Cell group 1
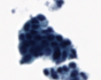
Gynecologic cytology (Pap test).
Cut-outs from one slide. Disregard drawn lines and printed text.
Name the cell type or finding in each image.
Endocervical cell(s). Category: normal cellular component.
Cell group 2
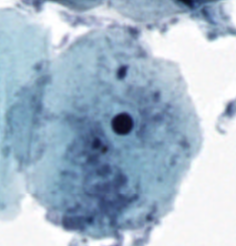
Superficial squamous cell(s). Category: normal cellular component.
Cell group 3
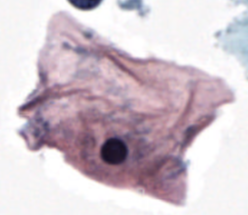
The finding here is superficial squamous cell(s).
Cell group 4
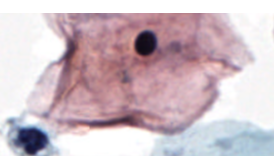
Superficial squamous cell(s).
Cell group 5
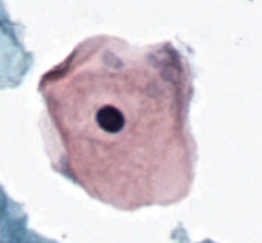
The finding here is superficial squamous cell(s).